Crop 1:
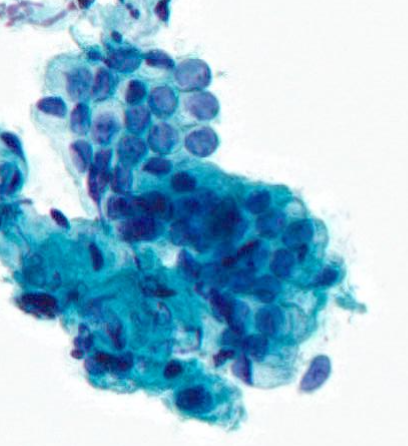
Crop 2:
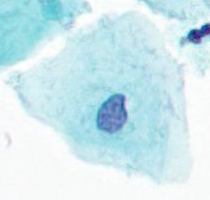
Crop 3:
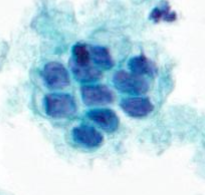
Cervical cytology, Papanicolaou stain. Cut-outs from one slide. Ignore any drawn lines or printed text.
Crop 1: endocervical glandular cell(s)
Crop 2: intermediate squamous cell(s)
Crop 3: endocervical glandular cell(s)